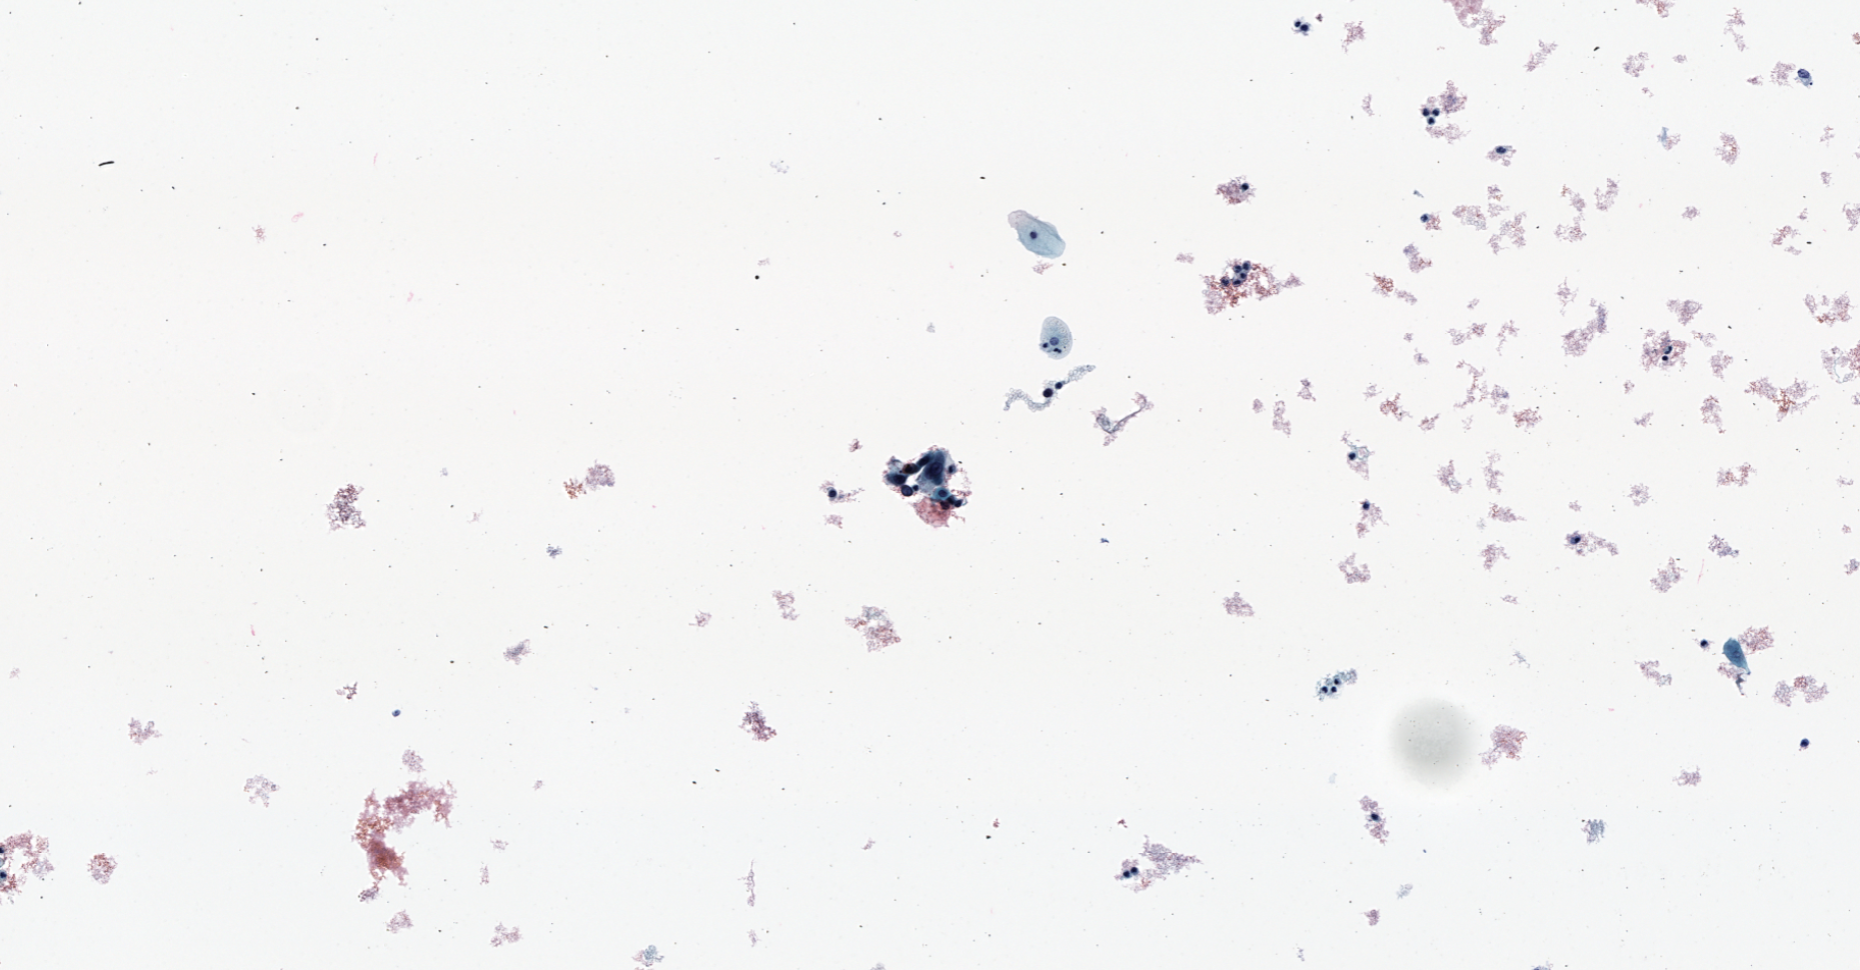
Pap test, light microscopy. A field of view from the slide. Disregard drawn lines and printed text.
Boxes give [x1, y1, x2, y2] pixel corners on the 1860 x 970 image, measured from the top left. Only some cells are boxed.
Squamous metaplasia at [998, 298, 1113, 386]
Lymphocyte(s) at [1216, 173, 1268, 217]
Lymphocyte(s) at [1349, 489, 1395, 539]
Polymorphonuclear neutrophil(s) at [1773, 712, 1839, 795]